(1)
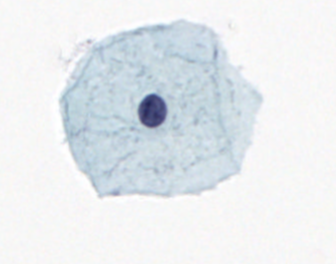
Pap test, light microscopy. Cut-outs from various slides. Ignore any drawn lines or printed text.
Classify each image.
Interpretation: intermediate squamous cell(s).
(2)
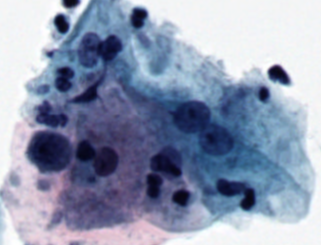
Seen here: squamous cell(s) with repair (category: non-neoplastic finding).
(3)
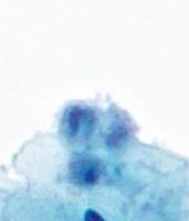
Trichomonas vaginalis. Category: organism.
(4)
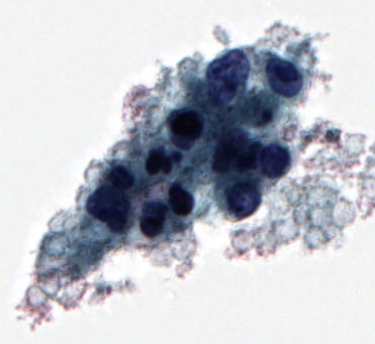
HSIL.